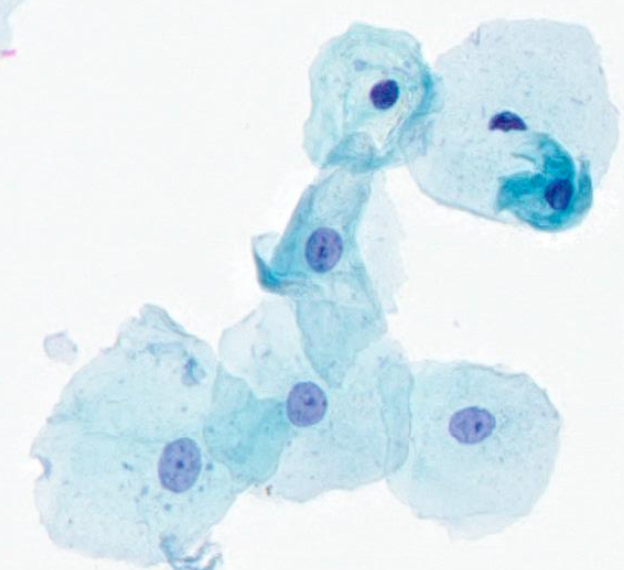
Cervical Pap test under the microscope.
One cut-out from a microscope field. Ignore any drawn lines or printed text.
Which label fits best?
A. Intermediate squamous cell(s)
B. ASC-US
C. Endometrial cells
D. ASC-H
A. Intermediate squamous cell(s)